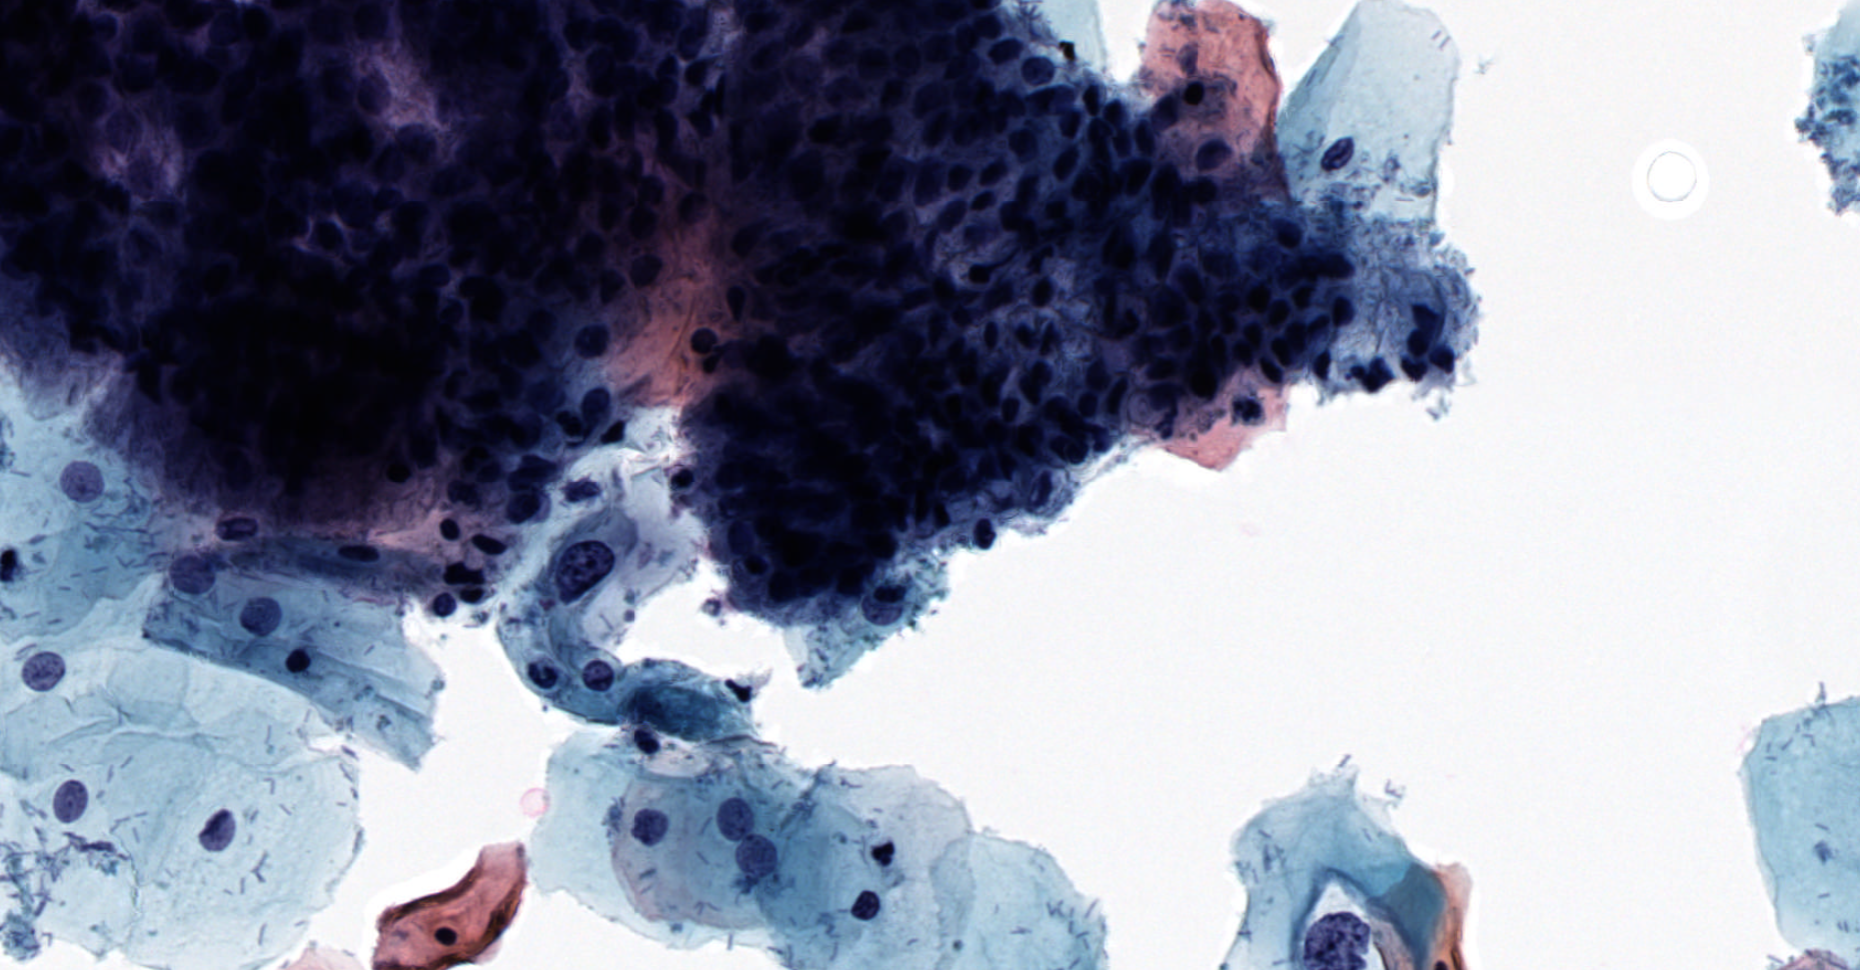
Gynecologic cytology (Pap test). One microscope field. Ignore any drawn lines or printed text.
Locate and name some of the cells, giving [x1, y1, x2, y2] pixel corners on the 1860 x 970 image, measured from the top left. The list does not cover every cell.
1. Endocervical glandular cell(s): [2, 12, 1530, 501]
2. Intermediate squamous cell(s): [13, 565, 360, 958]
3. Superficial squamous cell(s): [376, 820, 553, 967]